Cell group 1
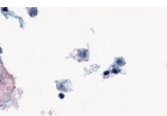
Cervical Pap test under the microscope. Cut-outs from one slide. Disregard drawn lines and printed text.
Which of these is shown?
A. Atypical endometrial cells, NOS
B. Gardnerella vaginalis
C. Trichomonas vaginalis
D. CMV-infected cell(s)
C. Trichomonas vaginalis
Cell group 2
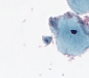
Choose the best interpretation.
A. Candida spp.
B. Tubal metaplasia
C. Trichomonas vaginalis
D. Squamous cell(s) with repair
C. Trichomonas vaginalis
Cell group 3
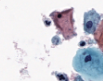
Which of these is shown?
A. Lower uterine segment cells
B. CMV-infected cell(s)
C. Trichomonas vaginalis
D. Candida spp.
C. Trichomonas vaginalis